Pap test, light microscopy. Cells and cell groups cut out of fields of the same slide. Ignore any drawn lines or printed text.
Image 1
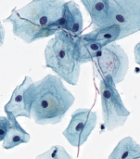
Fungal organisms morphologically consistent with Candida spp.
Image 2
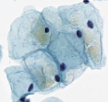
Superficial squamous cell(s).
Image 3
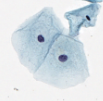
Interpretation: intermediate squamous cell(s).
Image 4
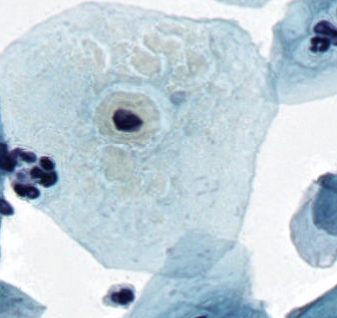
This shows superficial squamous cell(s).